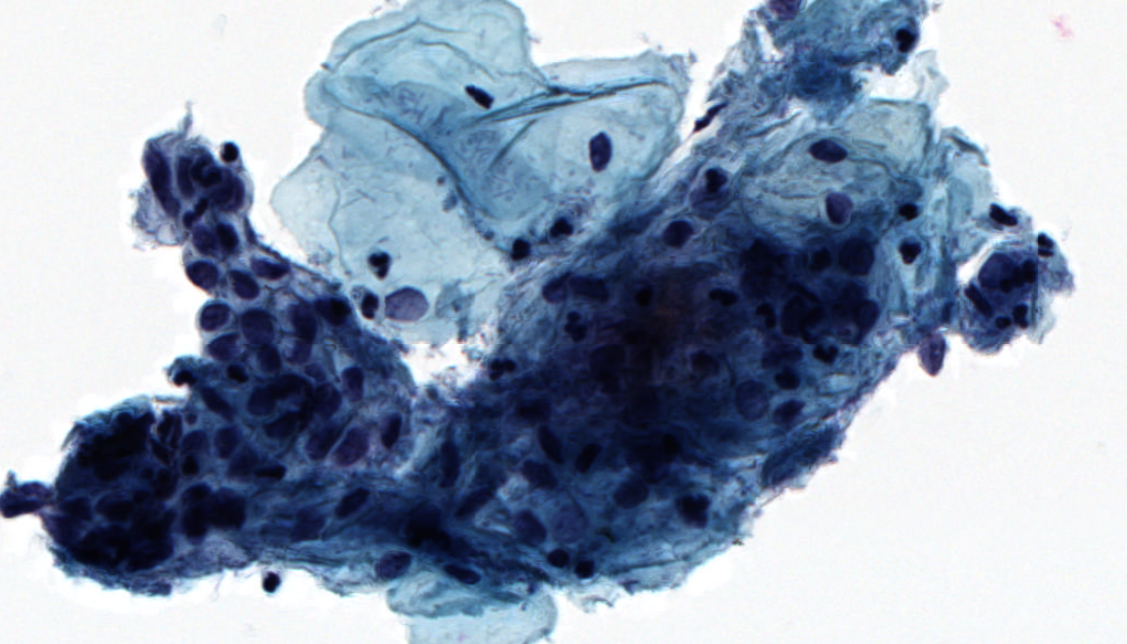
Cervical Pap test under the microscope.
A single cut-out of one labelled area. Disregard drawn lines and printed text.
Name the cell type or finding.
Read as squamous cell(s) with repair.